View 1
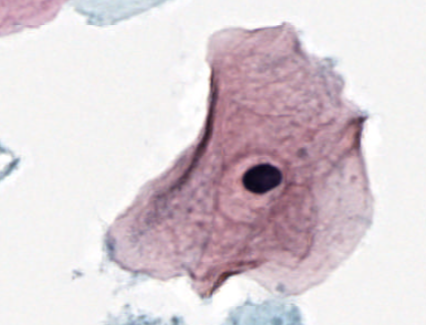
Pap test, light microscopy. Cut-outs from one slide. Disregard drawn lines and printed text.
The finding here is superficial squamous cell(s).
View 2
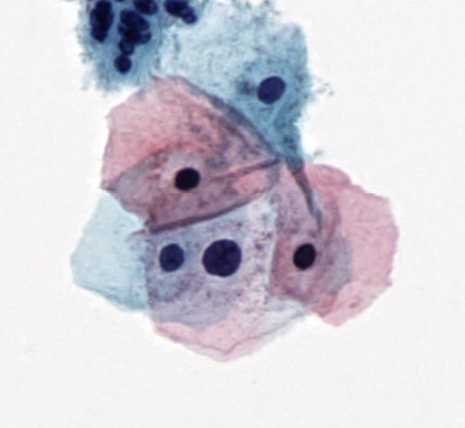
Interpretation: Gardnerella vaginalis.
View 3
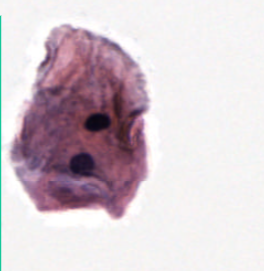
Interpretation: Gardnerella vaginalis.
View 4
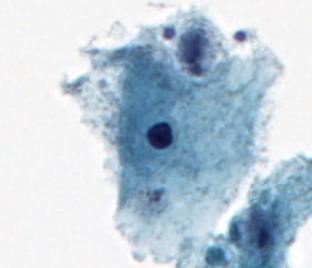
Interpretation: Gardnerella vaginalis.
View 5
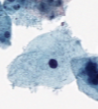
Interpretation: Gardnerella vaginalis.